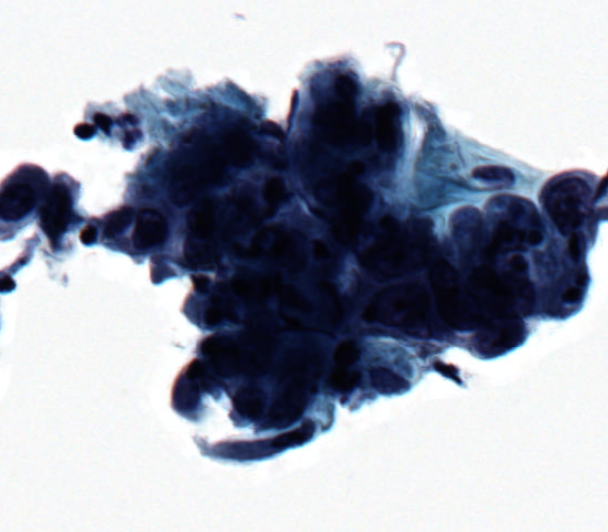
Papanicolaou-stained cervical cytology.
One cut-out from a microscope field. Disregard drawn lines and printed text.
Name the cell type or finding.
Adenocarcinoma, not otherwise specified. Category: epithelial cell abnormality, glandular.